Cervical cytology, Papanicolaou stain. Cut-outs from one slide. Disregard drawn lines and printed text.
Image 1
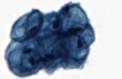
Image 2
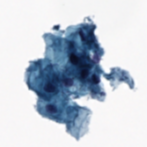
{"image_1": "superficial squamous cell(s)", "image_2": "Gardnerella vaginalis"}